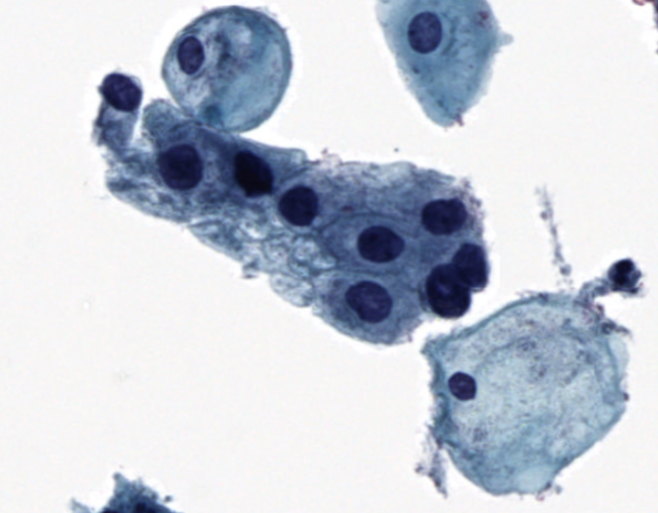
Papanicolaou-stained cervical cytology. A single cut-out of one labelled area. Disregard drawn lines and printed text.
{"finding": "ASC-US", "category": "epithelial cell abnormality, squamous"}